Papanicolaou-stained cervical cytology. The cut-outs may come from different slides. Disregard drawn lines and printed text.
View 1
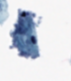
Finding: Gardnerella vaginalis (shift in flora suggestive of bacterial vaginosis)
Category: organism
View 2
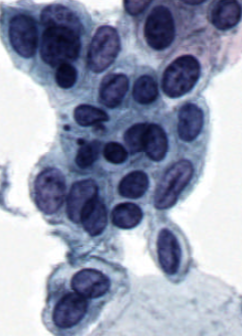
Finding: HSIL
Category: epithelial cell abnormality, squamous